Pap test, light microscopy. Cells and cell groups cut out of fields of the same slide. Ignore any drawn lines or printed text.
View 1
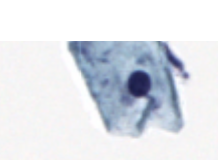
Seen here: intermediate squamous cell(s) (category: normal cellular component).
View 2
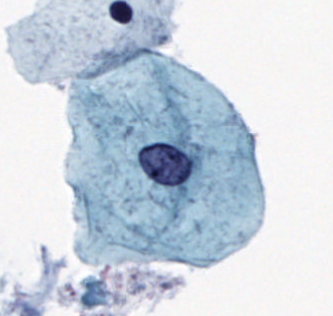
Read as intermediate squamous cell(s).